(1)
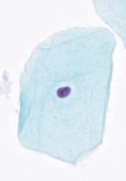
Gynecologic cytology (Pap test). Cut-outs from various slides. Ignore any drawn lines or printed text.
Intermediate squamous cell(s). Category: normal cellular component.
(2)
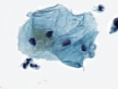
Intermediate squamous cell(s). Category: normal cellular component.
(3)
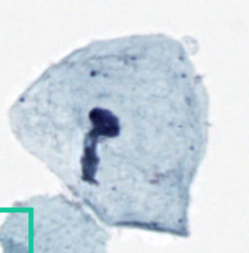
Interpretation: superficial squamous cell(s).
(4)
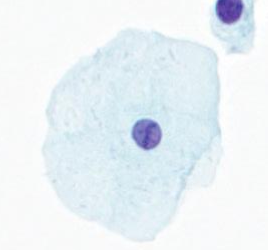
ASC-US.